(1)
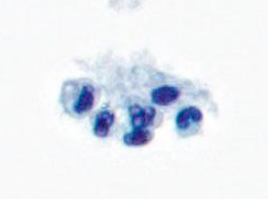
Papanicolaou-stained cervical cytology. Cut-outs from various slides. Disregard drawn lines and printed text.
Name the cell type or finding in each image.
Read as polymorphonuclear neutrophil(s).
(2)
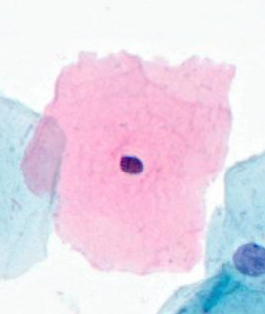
Read as superficial squamous cell(s).
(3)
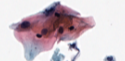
This shows superficial squamous cell(s).
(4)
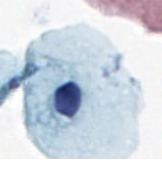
Intermediate squamous cell(s).
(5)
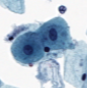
The finding here is squamous metaplasia.
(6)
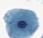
Seen here: intermediate squamous cell(s) (category: normal cellular component).
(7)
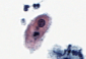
Keratotic change.
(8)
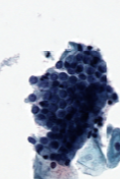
Endocervical cell(s). Category: normal cellular component.